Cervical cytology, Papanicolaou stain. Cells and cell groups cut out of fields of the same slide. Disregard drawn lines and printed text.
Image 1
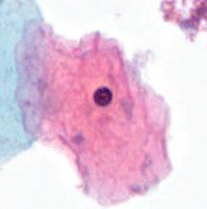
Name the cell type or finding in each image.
The finding here is superficial squamous cell(s).
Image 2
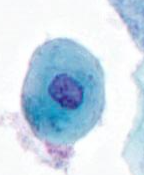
Atypical squamous cells, cannot exclude HSIL (ASC-H). Category: epithelial cell abnormality, squamous.
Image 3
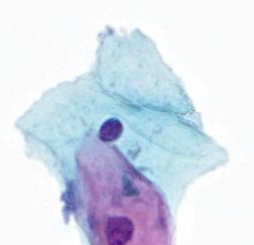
Atypical squamous cells of undetermined significance (ASC-US). Category: epithelial cell abnormality, squamous.
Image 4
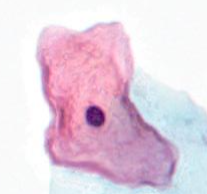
Interpretation: superficial squamous cell(s).
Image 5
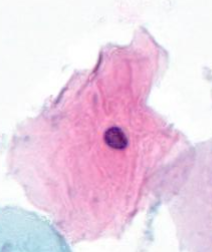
Seen here: superficial squamous cell(s) (category: normal cellular component).
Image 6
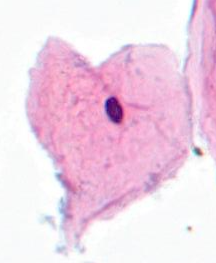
Seen here: superficial squamous cell(s) (category: normal cellular component).
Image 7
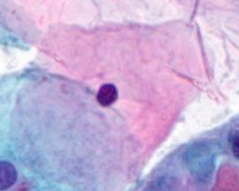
Interpretation: superficial squamous cell(s).
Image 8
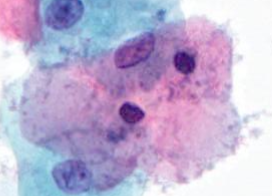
Seen here: LSIL (category: epithelial cell abnormality, squamous).